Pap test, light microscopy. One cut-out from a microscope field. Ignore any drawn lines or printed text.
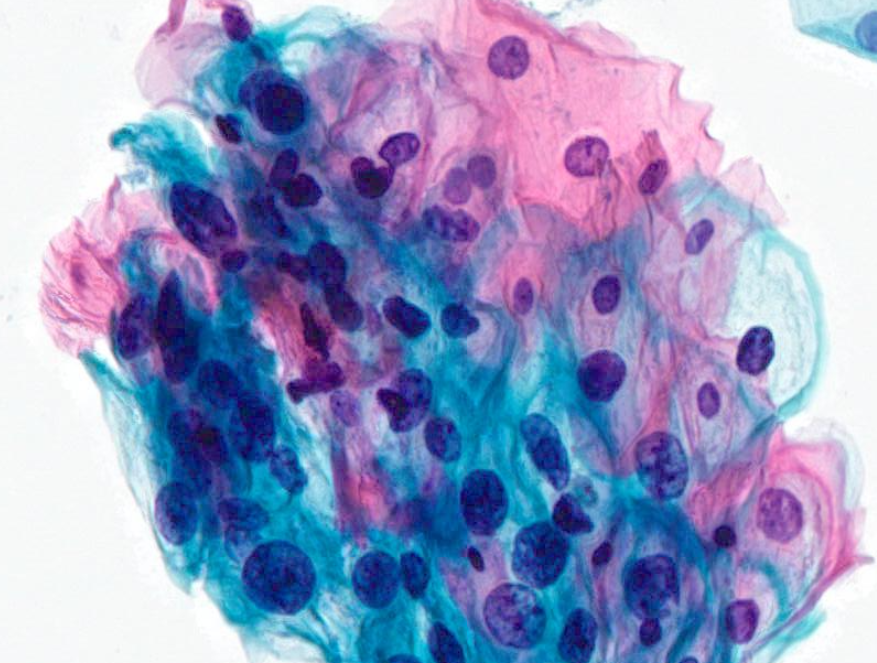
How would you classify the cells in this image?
The finding here is LSIL.